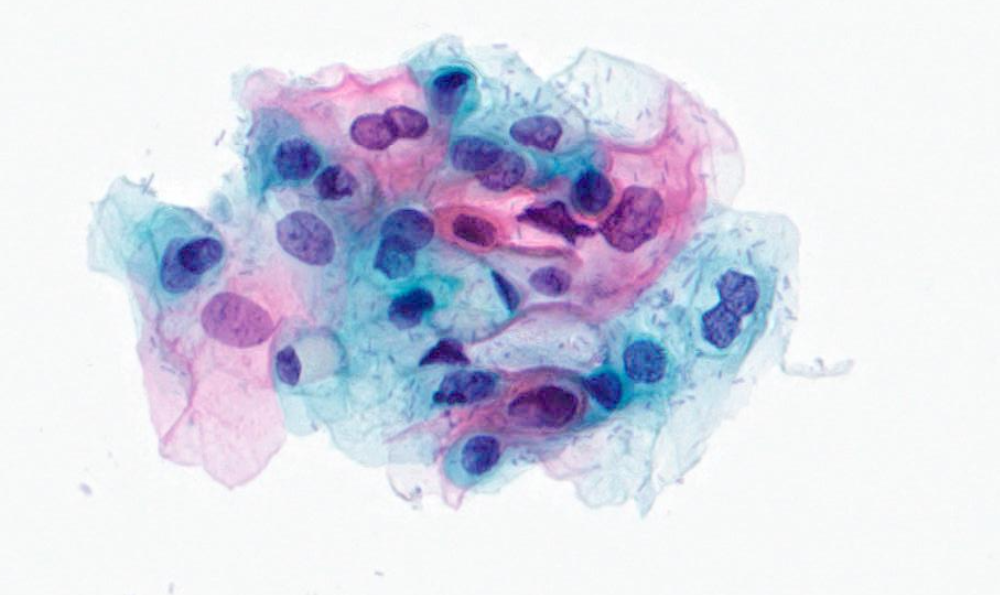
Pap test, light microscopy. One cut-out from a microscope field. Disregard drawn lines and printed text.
Interpretation: LSIL.